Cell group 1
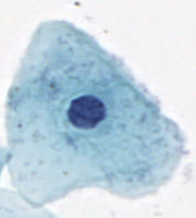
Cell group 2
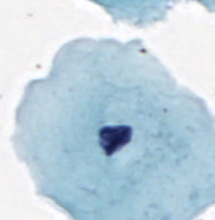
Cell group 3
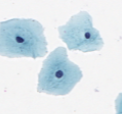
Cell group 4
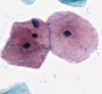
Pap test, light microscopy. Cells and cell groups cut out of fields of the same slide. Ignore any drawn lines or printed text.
Cell group 1: intermediate squamous cell(s)
Cell group 2: intermediate squamous cell(s)
Cell group 3: intermediate squamous cell(s)
Cell group 4: superficial squamous cell(s)